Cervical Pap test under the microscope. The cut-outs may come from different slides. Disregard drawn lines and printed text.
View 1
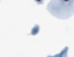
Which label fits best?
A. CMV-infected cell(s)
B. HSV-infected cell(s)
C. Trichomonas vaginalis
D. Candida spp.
C. Trichomonas vaginalis
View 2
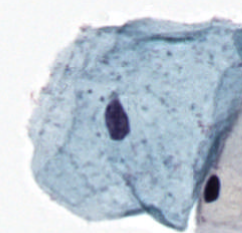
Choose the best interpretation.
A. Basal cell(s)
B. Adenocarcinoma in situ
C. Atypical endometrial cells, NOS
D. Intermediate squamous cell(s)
D. Intermediate squamous cell(s)
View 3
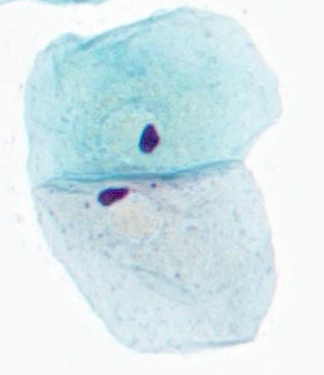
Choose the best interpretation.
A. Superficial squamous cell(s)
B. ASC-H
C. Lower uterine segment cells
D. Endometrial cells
A. Superficial squamous cell(s)